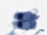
Cervical Pap test under the microscope.
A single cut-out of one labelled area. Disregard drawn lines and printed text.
Read as tubal metaplasia.